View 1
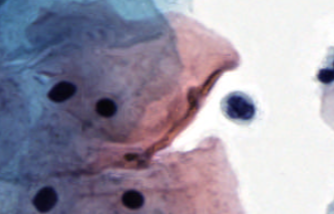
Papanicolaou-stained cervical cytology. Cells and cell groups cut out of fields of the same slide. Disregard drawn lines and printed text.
Interpretation: superficial squamous cell(s).
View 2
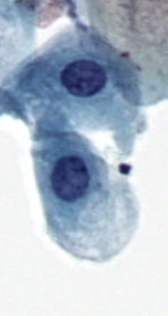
Read as squamous metaplasia.
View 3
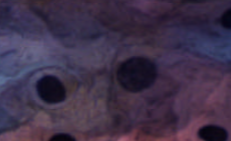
The finding here is intermediate squamous cell(s).
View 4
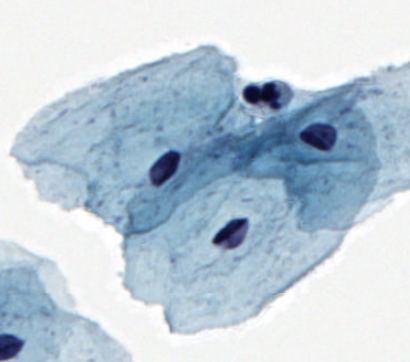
This shows intermediate squamous cell(s).
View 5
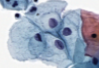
Read as atypical squamous cells of undetermined significance (ASC-US).
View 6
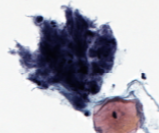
Bacteria morphologically consistent with Actinomyces spp. Category: organism.
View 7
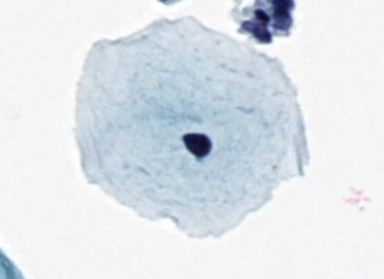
Superficial squamous cell(s).
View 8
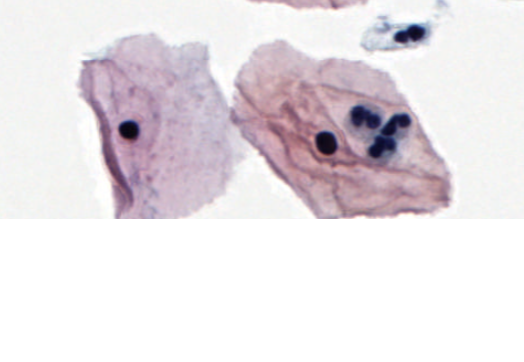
Interpretation: superficial squamous cell(s).